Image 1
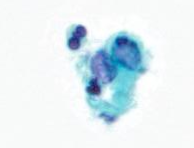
Cervical cytology, Papanicolaou stain.
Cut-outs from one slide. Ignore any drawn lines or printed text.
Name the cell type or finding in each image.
Read as histiocyte(s).
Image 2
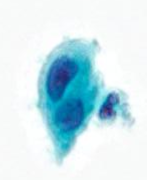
Squamous metaplasia.
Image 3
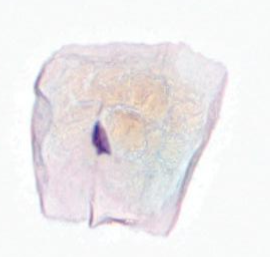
Interpretation: superficial squamous cell(s).
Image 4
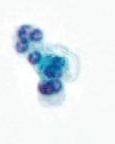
Interpretation: neutrophil(s).
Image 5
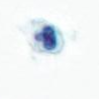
Neutrophil(s).